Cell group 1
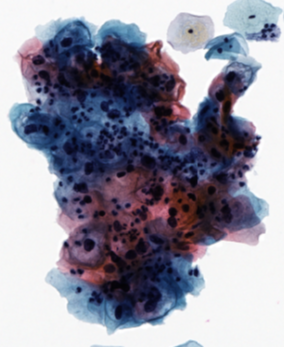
Gynecologic cytology (Pap test).
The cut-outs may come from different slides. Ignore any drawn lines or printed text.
Low-grade squamous intraepithelial lesion (LSIL). Category: epithelial cell abnormality, squamous.
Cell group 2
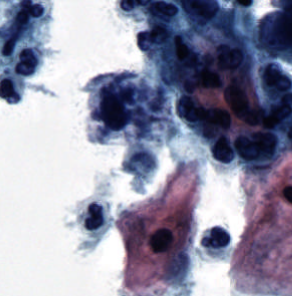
Seen here: Trichomonas vaginalis (category: organism).
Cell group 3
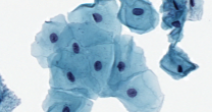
Intermediate squamous cell(s).
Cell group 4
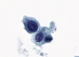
ASC-H. Category: epithelial cell abnormality, squamous.
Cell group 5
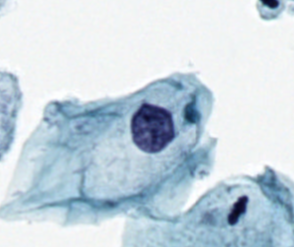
Low-grade squamous intraepithelial lesion (LSIL).
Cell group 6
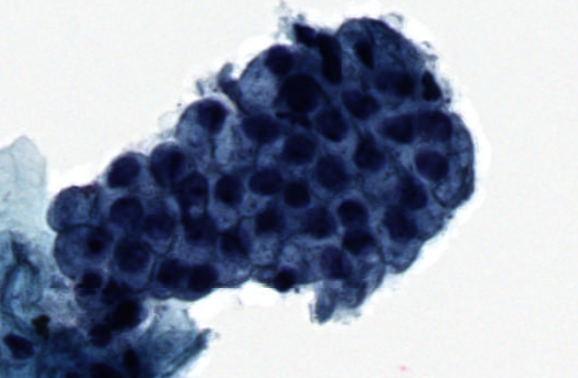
Endocervical cell(s). Category: normal cellular component.
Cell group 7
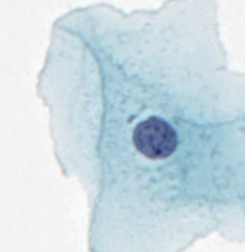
This shows intermediate squamous cell(s).
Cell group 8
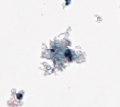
Seen here: fungal organisms morphologically consistent with Candida spp. (category: organism).